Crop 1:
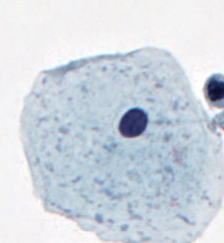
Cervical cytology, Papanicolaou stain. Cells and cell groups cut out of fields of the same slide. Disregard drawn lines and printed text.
Finding: intermediate squamous cell(s)
Category: normal cellular component
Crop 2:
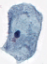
Finding: intermediate squamous cell(s)
Category: normal cellular component
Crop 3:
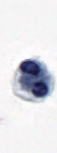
Finding: polymorphonuclear neutrophil(s)